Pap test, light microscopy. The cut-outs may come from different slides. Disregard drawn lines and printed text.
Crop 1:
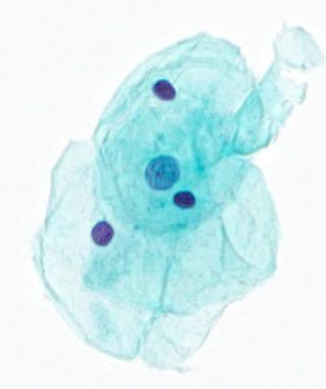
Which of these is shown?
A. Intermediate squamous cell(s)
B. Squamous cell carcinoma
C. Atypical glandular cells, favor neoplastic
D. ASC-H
A. Intermediate squamous cell(s)
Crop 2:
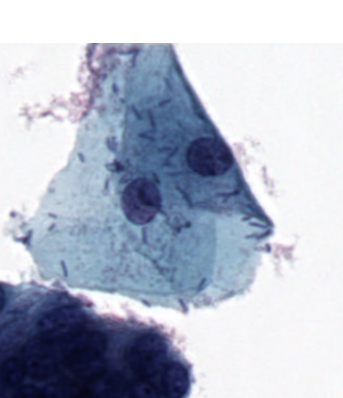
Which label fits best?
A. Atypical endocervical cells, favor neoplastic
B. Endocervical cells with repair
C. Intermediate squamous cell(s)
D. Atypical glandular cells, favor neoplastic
C. Intermediate squamous cell(s)
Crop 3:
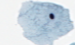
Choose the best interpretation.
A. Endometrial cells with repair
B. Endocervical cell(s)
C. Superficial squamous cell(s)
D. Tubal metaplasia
C. Superficial squamous cell(s)